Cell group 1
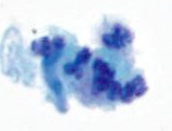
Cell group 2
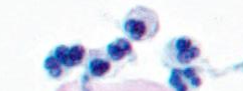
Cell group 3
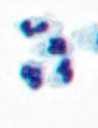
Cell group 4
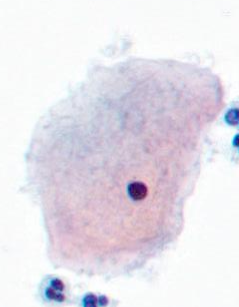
Cervical Pap test under the microscope.
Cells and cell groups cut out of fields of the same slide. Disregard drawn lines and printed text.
Cell group 1: neutrophil(s)
Cell group 2: neutrophil(s)
Cell group 3: neutrophil(s)
Cell group 4: superficial squamous cell(s)